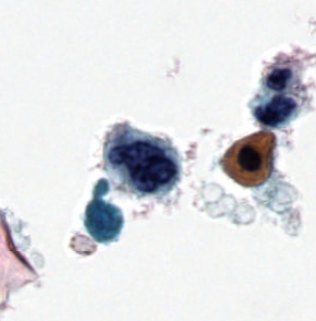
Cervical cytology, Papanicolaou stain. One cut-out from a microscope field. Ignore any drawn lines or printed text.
Interpretation: HSIL.